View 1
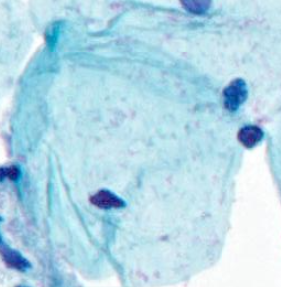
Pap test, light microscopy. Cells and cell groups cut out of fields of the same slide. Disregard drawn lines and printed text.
Finding: superficial squamous cell(s)
Category: normal cellular component
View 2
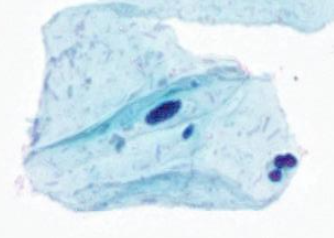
Finding: superficial squamous cell(s)
Category: normal cellular component
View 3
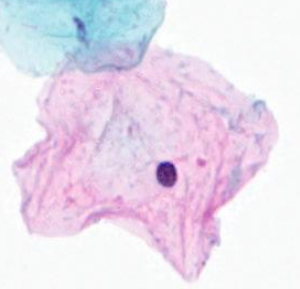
Finding: superficial squamous cell(s)
Category: normal cellular component